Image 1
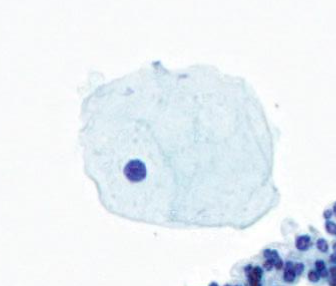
Gynecologic cytology (Pap test).
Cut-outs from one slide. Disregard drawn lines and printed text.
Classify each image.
Superficial squamous cell(s).
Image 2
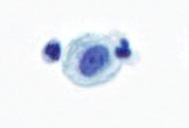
Parabasal cell(s). Category: normal cellular component.
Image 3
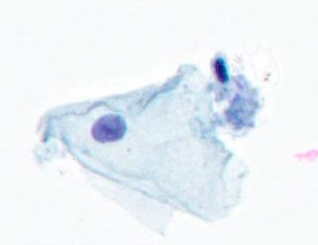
Read as intermediate squamous cell(s).
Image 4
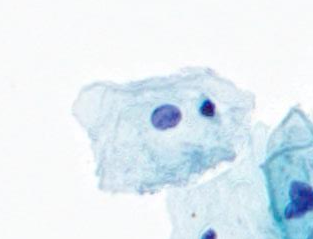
This shows intermediate squamous cell(s).
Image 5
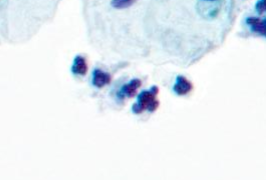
This shows neutrophil(s).